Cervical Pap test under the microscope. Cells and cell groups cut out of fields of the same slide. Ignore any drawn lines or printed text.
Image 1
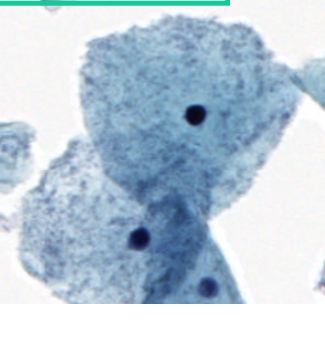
Gardnerella vaginalis.
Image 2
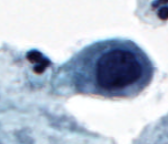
Read as atypical squamous cells, cannot exclude HSIL (ASC-H).
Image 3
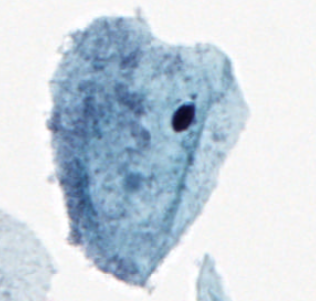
The finding here is Gardnerella vaginalis.
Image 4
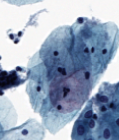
Gardnerella vaginalis. Category: organism.
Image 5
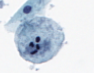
The finding here is Gardnerella vaginalis.